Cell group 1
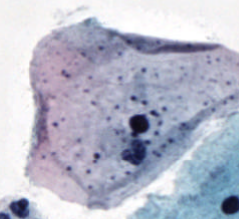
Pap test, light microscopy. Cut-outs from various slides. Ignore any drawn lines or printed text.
Seen here: superficial squamous cell(s) (category: normal cellular component).
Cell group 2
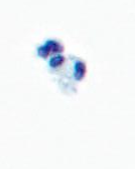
Polymorphonuclear neutrophil(s).
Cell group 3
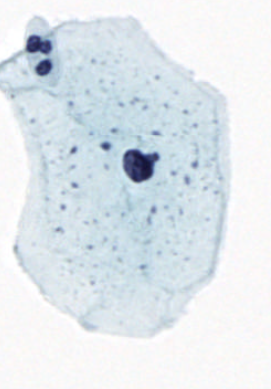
Seen here: superficial squamous cell(s) (category: normal cellular component).
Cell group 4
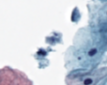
Interpretation: Trichomonas vaginalis.
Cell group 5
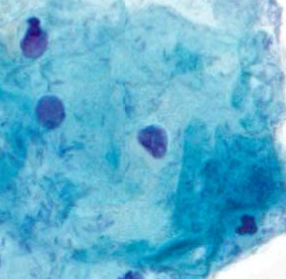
Read as Gardnerella vaginalis (shift in flora suggestive of bacterial vaginosis).